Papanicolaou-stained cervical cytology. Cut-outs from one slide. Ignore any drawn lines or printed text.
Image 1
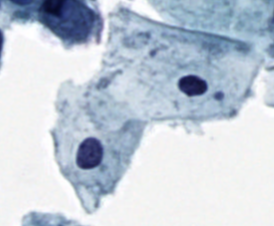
Seen here: superficial squamous cell(s) (category: normal cellular component).
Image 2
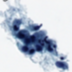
Endocervical cell(s).